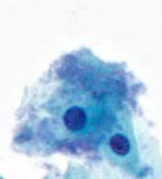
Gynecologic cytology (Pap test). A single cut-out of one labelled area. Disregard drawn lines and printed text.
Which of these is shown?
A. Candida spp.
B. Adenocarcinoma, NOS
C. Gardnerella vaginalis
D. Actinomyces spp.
C. Gardnerella vaginalis